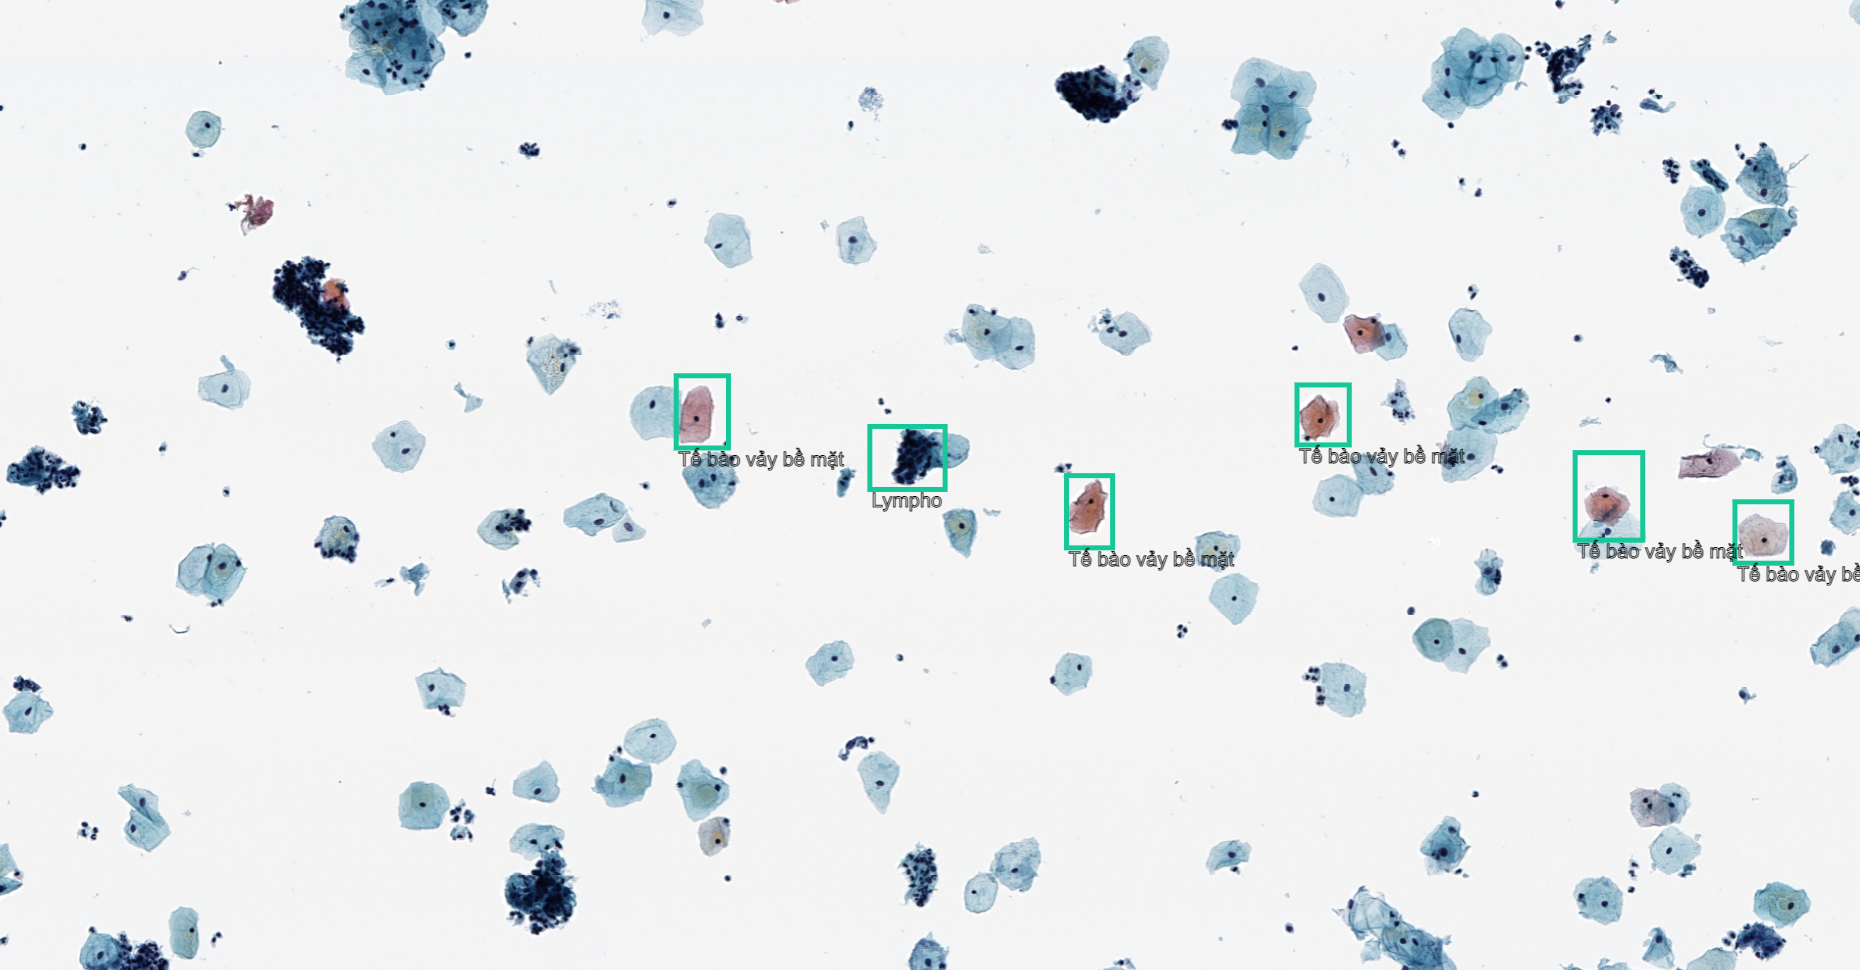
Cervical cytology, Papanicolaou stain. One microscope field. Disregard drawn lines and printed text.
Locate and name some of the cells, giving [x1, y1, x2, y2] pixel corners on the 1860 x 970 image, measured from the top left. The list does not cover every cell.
- [676, 376, 728, 448]: superficial squamous cell(s)
- [1067, 476, 1113, 548]: superficial squamous cell(s)
- [1297, 385, 1349, 445]: superficial squamous cell(s)
- [1575, 453, 1643, 540]: superficial squamous cell(s)
- [1735, 502, 1792, 563]: superficial squamous cell(s)